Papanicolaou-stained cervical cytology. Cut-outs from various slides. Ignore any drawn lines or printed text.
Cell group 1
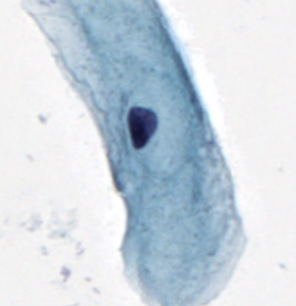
The finding here is intermediate squamous cell(s).
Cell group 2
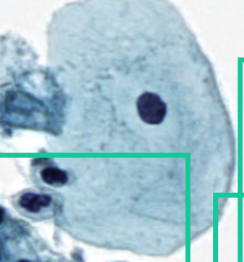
Intermediate squamous cell(s). Category: normal cellular component.